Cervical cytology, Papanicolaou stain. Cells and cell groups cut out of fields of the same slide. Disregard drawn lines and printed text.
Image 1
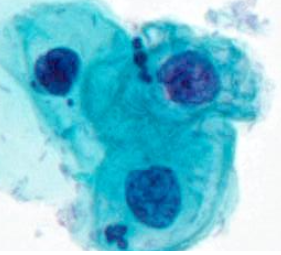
Finding: low-grade squamous intraepithelial lesion (LSIL)
Category: epithelial cell abnormality, squamous
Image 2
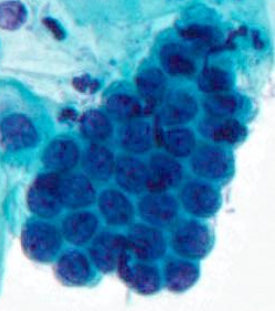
Finding: endocervical cell(s)
Category: normal cellular component
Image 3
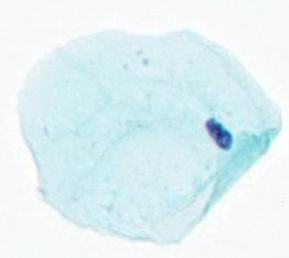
Finding: superficial squamous cell(s)
Category: normal cellular component
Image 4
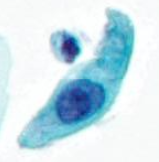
Finding: ASC-H
Category: epithelial cell abnormality, squamous
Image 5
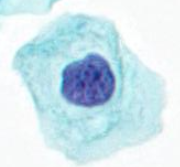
Finding: low-grade squamous intraepithelial lesion (LSIL)
Category: epithelial cell abnormality, squamous